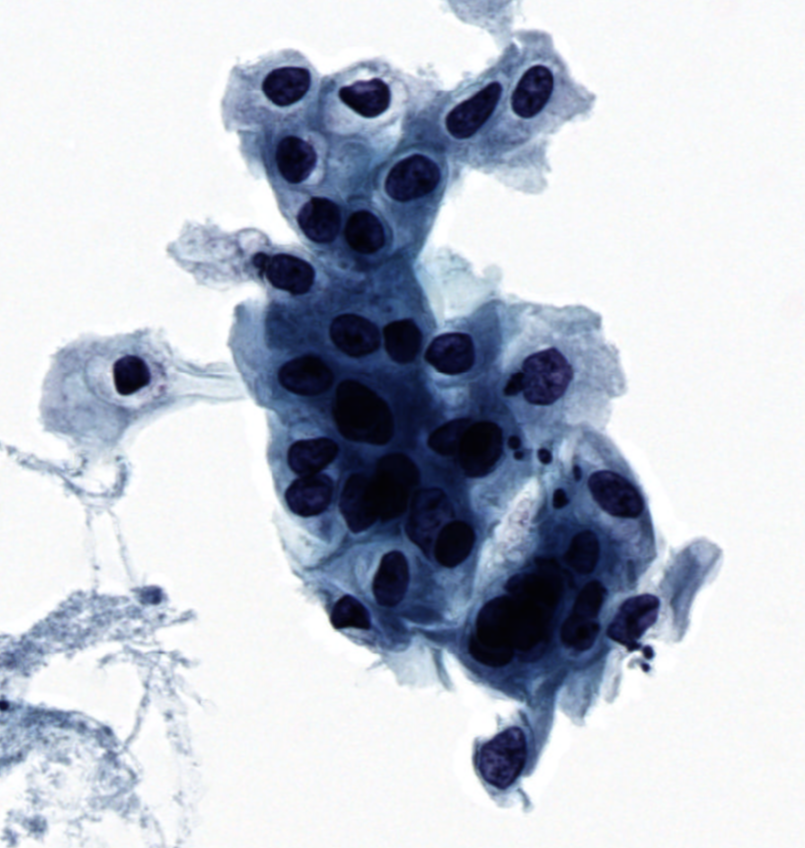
Pap test, light microscopy.
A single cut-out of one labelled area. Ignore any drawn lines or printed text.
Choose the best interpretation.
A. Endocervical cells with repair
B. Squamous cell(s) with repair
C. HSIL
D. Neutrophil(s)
C. HSIL